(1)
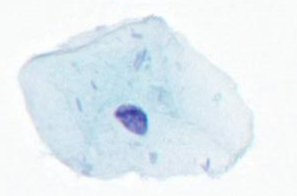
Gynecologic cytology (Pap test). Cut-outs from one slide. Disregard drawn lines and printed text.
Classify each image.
Interpretation: intermediate squamous cell(s).
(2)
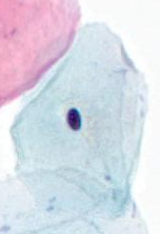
This shows superficial squamous cell(s).
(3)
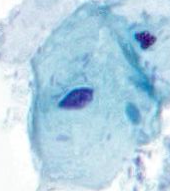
Read as superficial squamous cell(s).
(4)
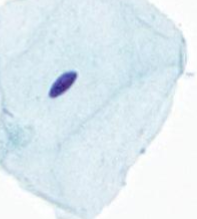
Seen here: superficial squamous cell(s) (category: normal cellular component).
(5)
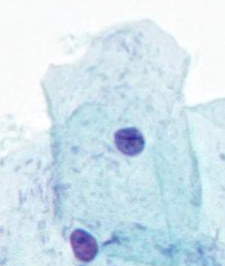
Intermediate squamous cell(s). Category: normal cellular component.
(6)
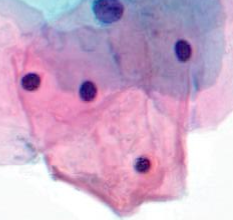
Interpretation: superficial squamous cell(s).
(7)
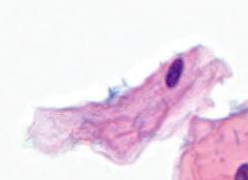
Read as superficial squamous cell(s).
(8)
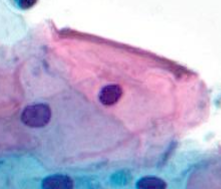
Superficial squamous cell(s). Category: normal cellular component.